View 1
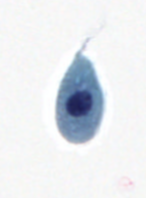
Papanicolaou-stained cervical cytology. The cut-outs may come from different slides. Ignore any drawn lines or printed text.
Interpretation: parabasal cell(s).
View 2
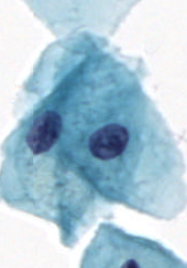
This shows intermediate squamous cell(s).
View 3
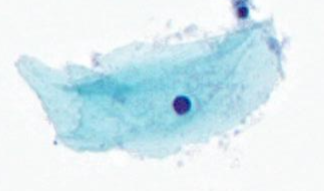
Superficial squamous cell(s). Category: normal cellular component.
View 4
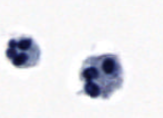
This shows polymorphonuclear neutrophil(s).
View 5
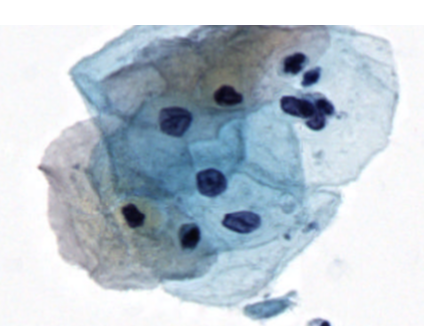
Seen here: intermediate squamous cell(s) (category: normal cellular component).